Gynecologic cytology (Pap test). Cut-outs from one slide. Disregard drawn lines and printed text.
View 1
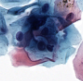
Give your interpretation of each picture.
Read as LSIL.
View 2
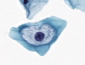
Interpretation: LSIL.
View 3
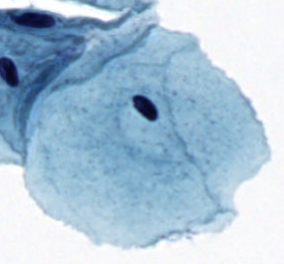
The finding here is intermediate squamous cell(s).
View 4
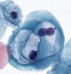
Read as LSIL.
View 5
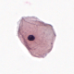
This shows superficial squamous cell(s).